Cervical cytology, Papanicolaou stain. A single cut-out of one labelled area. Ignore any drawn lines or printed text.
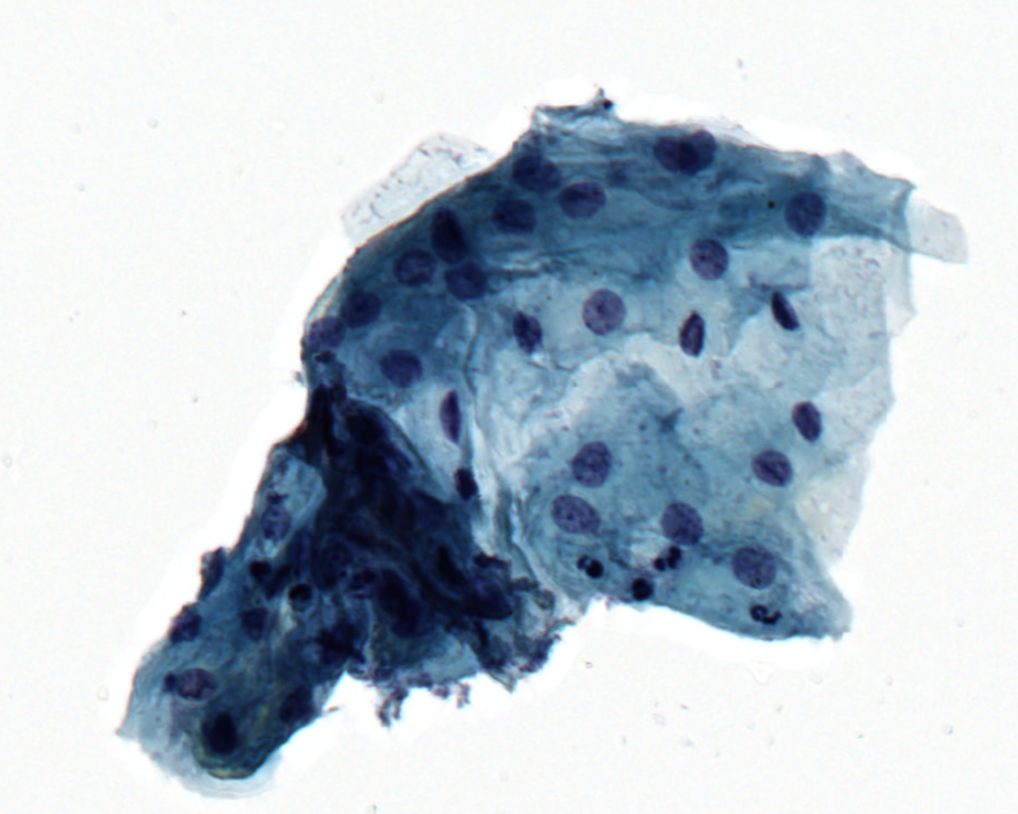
Interpretation: intermediate squamous cell(s).